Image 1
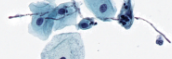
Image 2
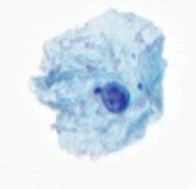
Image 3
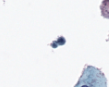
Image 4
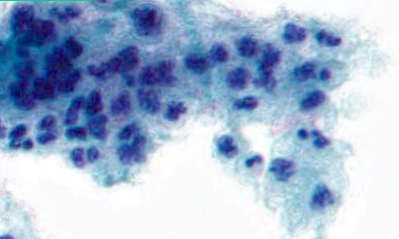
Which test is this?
Cervical cytology, Papanicolaou stain.
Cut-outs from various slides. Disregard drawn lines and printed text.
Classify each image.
Image 1: Candida spp.
Image 2: intermediate squamous cell(s)
Image 3: Trichomonas vaginalis
Image 4: polymorphonuclear neutrophil(s)